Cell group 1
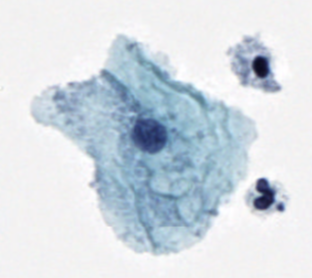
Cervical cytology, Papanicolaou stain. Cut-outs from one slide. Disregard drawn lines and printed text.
Seen here: intermediate squamous cell(s) (category: normal cellular component).
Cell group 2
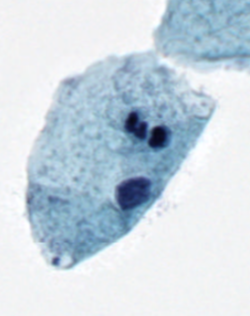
Interpretation: intermediate squamous cell(s).
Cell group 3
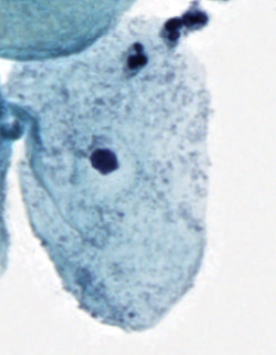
Interpretation: superficial squamous cell(s).
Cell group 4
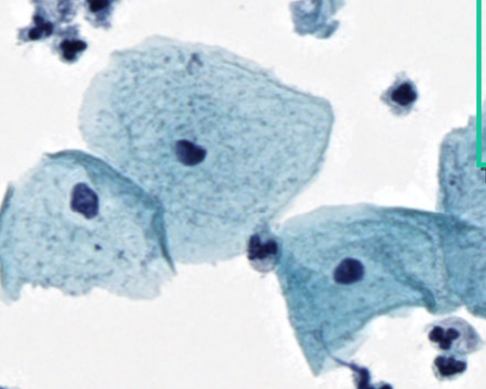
Seen here: intermediate squamous cell(s) (category: normal cellular component).
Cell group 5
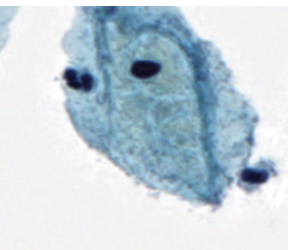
Superficial squamous cell(s). Category: normal cellular component.
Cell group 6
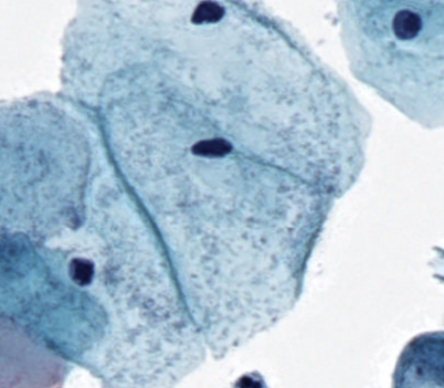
Seen here: superficial squamous cell(s) (category: normal cellular component).
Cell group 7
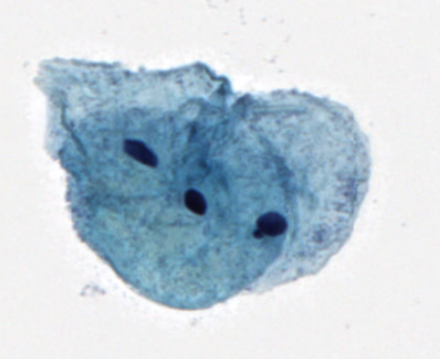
Superficial squamous cell(s). Category: normal cellular component.
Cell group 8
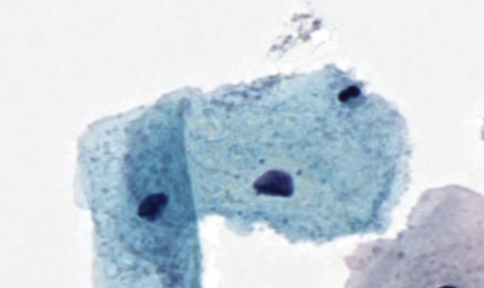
Seen here: intermediate squamous cell(s) (category: normal cellular component).